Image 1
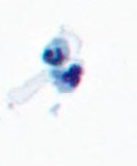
Pap test, light microscopy.
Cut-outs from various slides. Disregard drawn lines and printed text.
Interpretation: neutrophil(s).
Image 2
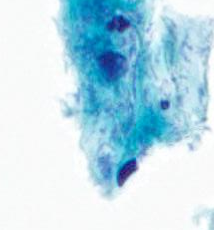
Shift in flora suggestive of bacterial vaginosis.
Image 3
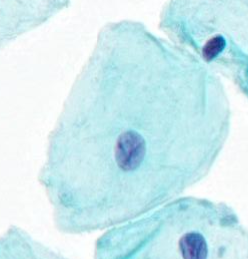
Interpretation: intermediate squamous cell(s).
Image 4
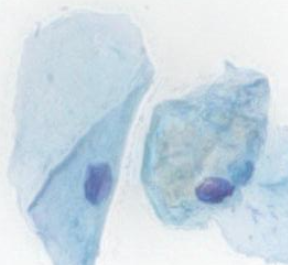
This shows intermediate squamous cell(s).